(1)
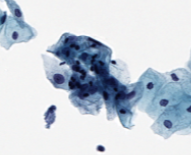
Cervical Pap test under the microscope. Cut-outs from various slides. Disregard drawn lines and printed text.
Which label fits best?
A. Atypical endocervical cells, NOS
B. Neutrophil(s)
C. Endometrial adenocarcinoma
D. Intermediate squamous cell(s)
D. Intermediate squamous cell(s)
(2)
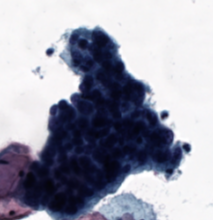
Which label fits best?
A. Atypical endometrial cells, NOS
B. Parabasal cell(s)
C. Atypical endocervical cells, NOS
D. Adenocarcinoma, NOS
C. Atypical endocervical cells, NOS
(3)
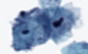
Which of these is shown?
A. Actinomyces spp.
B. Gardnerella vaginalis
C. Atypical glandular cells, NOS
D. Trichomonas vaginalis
B. Gardnerella vaginalis